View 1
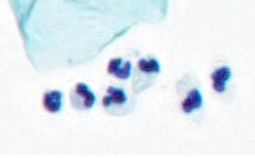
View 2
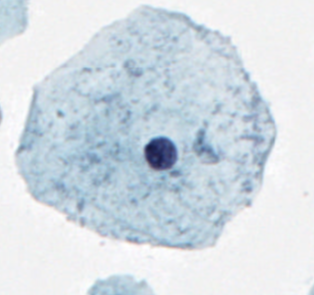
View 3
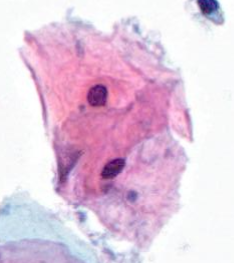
Gynecologic cytology (Pap test).
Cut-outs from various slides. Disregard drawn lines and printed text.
View 1: polymorphonuclear neutrophil(s)
View 2: intermediate squamous cell(s)
View 3: superficial squamous cell(s)